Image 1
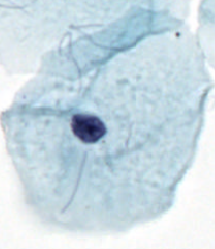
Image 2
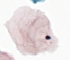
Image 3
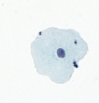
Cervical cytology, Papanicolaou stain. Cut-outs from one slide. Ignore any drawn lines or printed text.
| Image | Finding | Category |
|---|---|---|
| 1 | superficial squamous cell(s) | normal cellular component |
| 2 | superficial squamous cell(s) | normal cellular component |
| 3 | intermediate squamous cell(s) | normal cellular component |